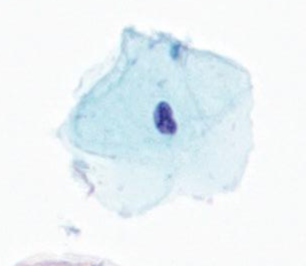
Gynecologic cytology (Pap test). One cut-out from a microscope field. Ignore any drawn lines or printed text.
Finding: intermediate squamous cell(s)
Category: normal cellular component